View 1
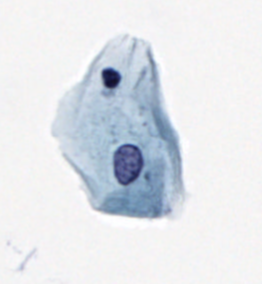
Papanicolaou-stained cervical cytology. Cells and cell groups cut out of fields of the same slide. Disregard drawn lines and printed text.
Intermediate squamous cell(s). Category: normal cellular component.
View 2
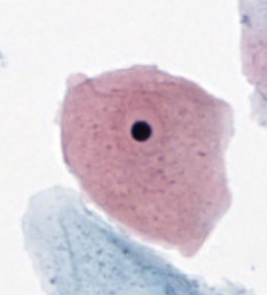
The finding here is superficial squamous cell(s).
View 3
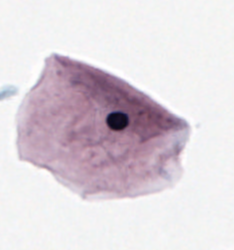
Read as superficial squamous cell(s).
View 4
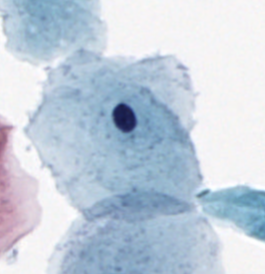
The finding here is superficial squamous cell(s).
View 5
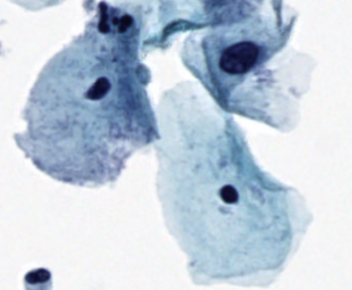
Superficial squamous cell(s).